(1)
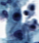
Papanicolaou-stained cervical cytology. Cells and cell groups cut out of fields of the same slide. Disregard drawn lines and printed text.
Seen here: squamous metaplasia (category: non-neoplastic finding).
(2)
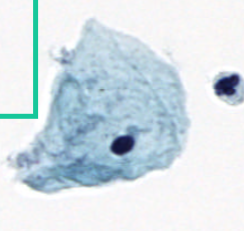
Superficial squamous cell(s).
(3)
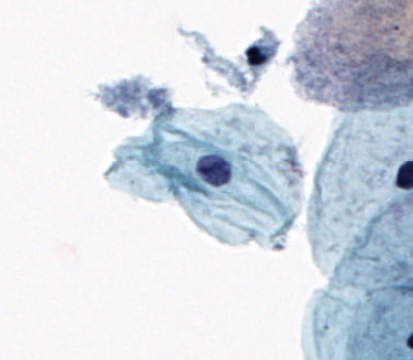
The finding here is intermediate squamous cell(s).
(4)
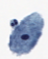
Gardnerella vaginalis (shift in flora suggestive of bacterial vaginosis). Category: organism.
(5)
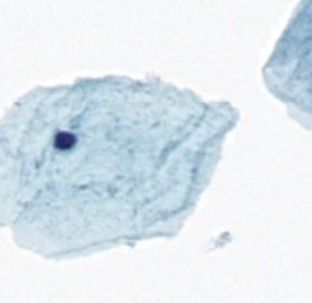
Interpretation: superficial squamous cell(s).